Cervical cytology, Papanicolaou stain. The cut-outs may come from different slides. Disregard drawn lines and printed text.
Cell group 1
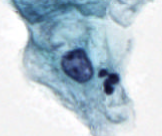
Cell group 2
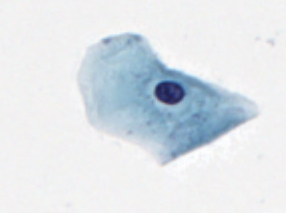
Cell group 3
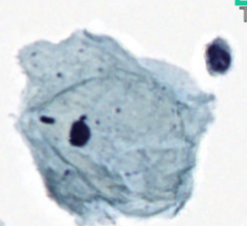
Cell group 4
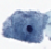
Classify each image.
Cell group 1: intermediate squamous cell(s)
Cell group 2: intermediate squamous cell(s)
Cell group 3: superficial squamous cell(s)
Cell group 4: Gardnerella vaginalis